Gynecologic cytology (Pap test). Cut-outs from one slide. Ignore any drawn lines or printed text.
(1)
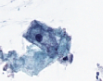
The finding here is Gardnerella vaginalis (shift in flora suggestive of bacterial vaginosis).
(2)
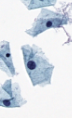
Interpretation: intermediate squamous cell(s).
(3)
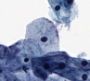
Interpretation: Gardnerella vaginalis (shift in flora suggestive of bacterial vaginosis).
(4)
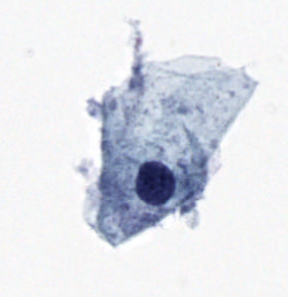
This shows Gardnerella vaginalis (shift in flora suggestive of bacterial vaginosis).
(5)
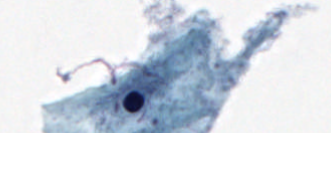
The finding here is superficial squamous cell(s).
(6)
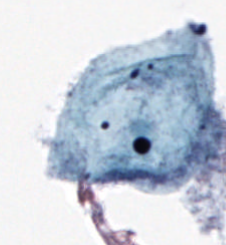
The finding here is superficial squamous cell(s).